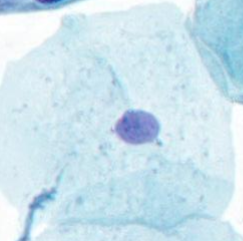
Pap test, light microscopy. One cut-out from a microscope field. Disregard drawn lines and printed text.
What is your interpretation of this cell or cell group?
The finding here is intermediate squamous cell(s).